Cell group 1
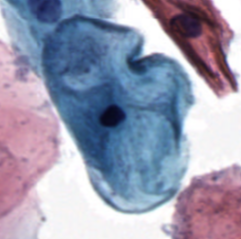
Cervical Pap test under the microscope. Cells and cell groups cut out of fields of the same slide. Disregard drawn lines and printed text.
Finding: superficial squamous cell(s)
Category: normal cellular component
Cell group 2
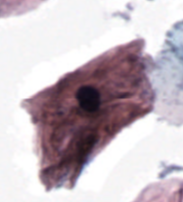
Finding: superficial squamous cell(s)
Category: normal cellular component
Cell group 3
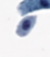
Finding: squamous metaplasia
Category: non-neoplastic finding
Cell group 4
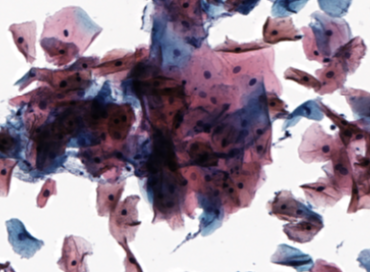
Finding: Candida spp.
Category: organism